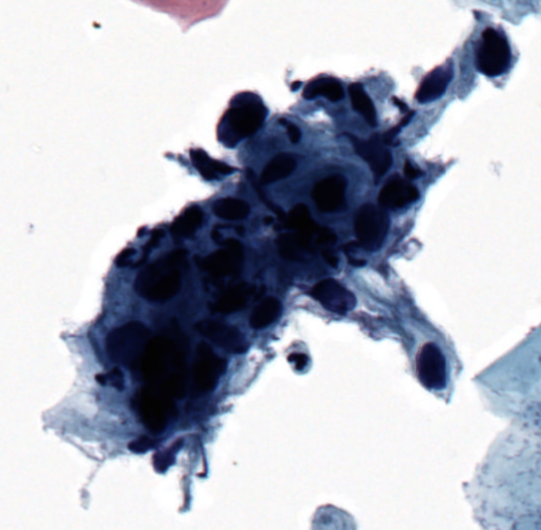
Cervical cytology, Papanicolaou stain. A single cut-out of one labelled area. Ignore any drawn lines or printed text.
{"finding": "ASC-H", "category": "epithelial cell abnormality, squamous"}